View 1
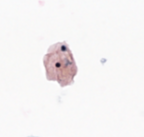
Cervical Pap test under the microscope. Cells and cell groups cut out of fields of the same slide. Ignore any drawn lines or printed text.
Read as superficial squamous cell(s).
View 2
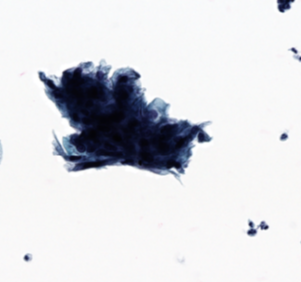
Read as LSIL.
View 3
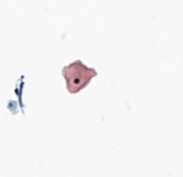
Superficial squamous cell(s). Category: normal cellular component.
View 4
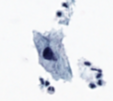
This shows LSIL.